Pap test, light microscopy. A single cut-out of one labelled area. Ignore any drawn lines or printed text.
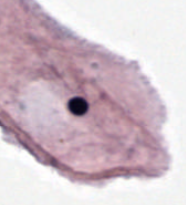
Finding: superficial squamous cell(s)
Category: normal cellular component